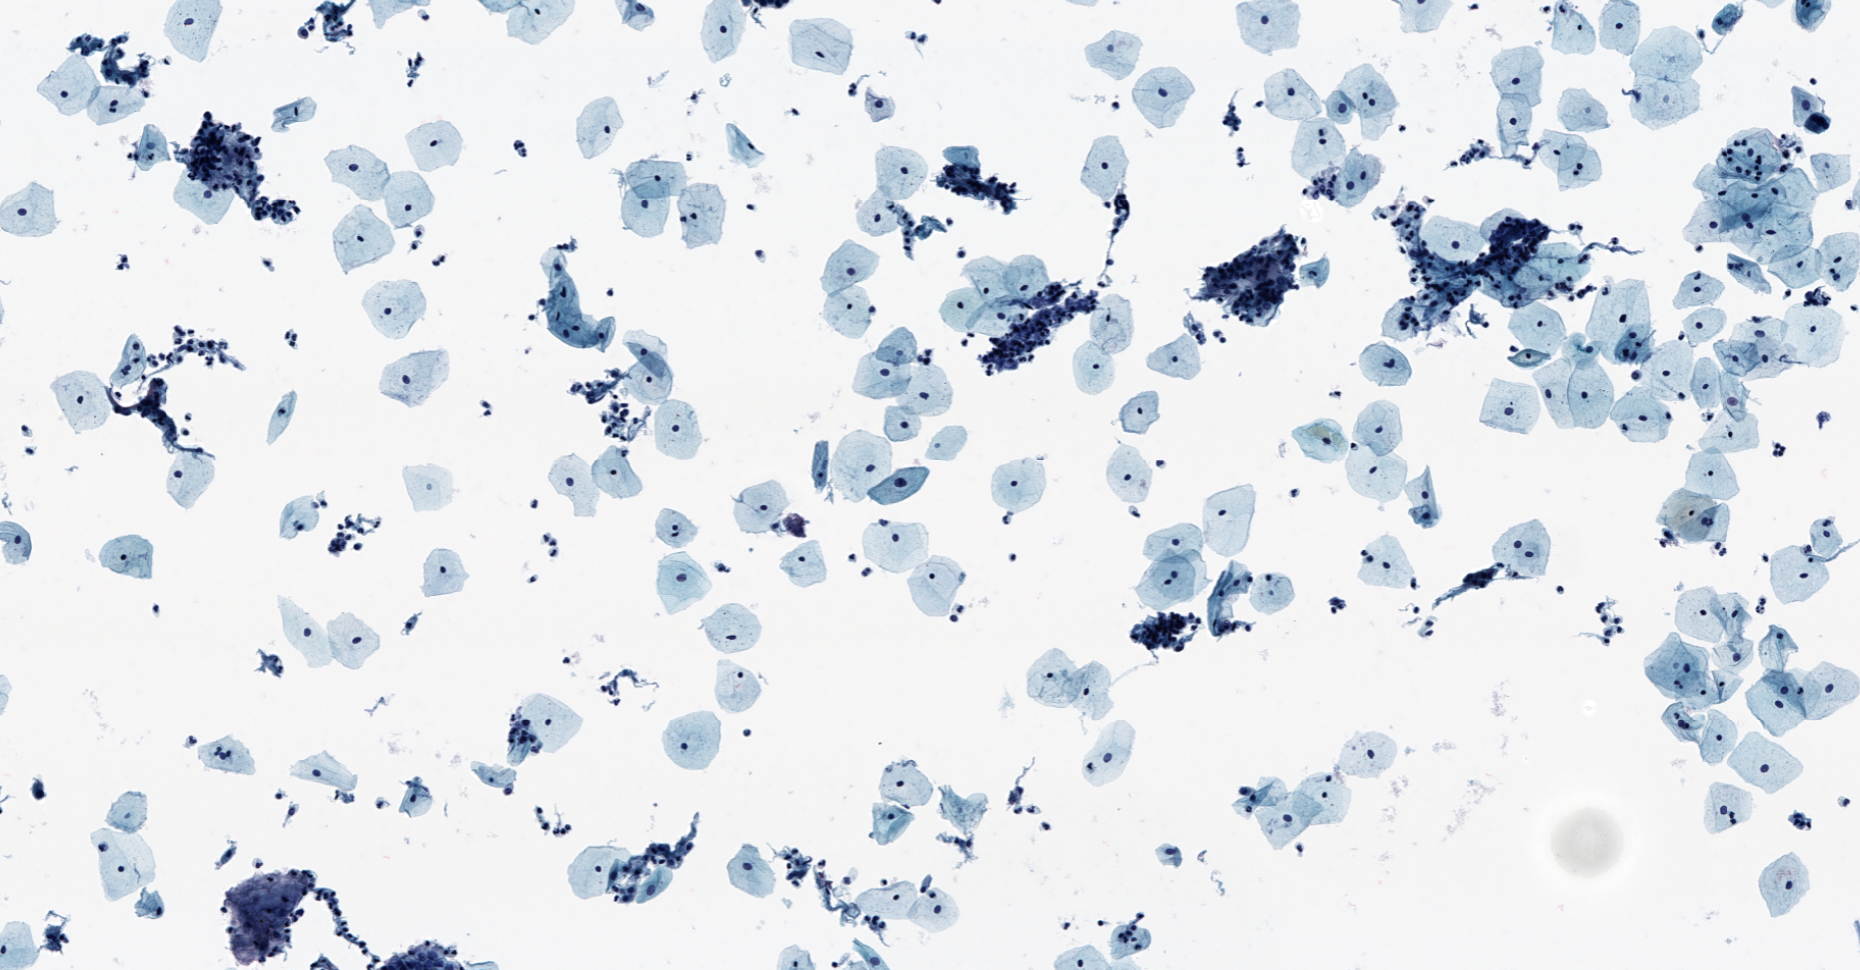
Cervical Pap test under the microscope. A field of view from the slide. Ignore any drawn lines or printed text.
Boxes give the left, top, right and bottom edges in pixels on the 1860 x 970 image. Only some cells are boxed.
- left=944, top=595, right=983, bottom=634: polymorphonuclear neutrophil(s)
- left=1442, top=130, right=1496, bottom=185: polymorphonuclear neutrophil(s)